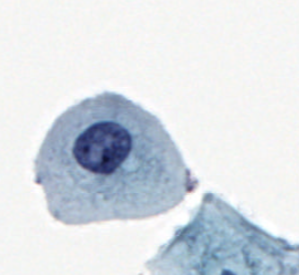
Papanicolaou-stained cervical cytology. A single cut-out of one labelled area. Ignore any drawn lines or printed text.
Squamous metaplasia. Category: non-neoplastic finding.